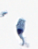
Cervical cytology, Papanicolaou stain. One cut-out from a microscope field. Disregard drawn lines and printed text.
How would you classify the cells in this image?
The finding here is endocervical glandular cell(s).